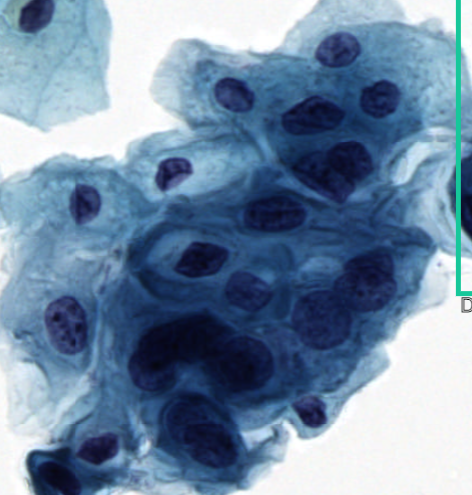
Pap test, light microscopy.
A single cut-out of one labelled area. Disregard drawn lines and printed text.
The finding here is low-grade squamous intraepithelial lesion (LSIL).